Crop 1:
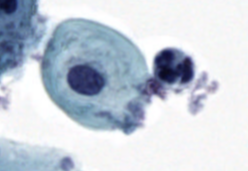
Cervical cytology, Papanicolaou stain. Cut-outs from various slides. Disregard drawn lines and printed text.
Finding: parabasal cell(s)
Category: normal cellular component
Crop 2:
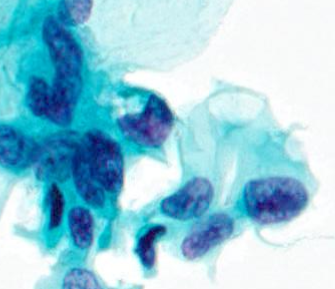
Finding: ASC-H
Category: epithelial cell abnormality, squamous
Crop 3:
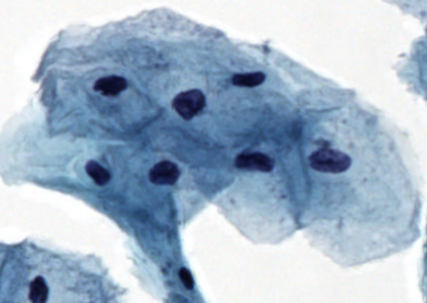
Finding: intermediate squamous cell(s)
Category: normal cellular component
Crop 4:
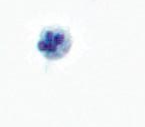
Finding: polymorphonuclear neutrophil(s)
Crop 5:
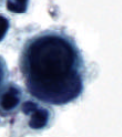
Finding: ASC-H
Category: epithelial cell abnormality, squamous
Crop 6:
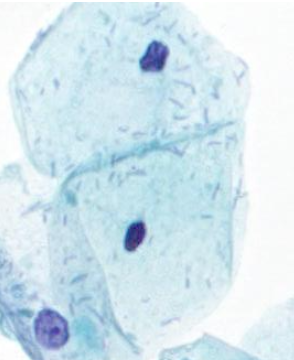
Finding: superficial squamous cell(s)
Category: normal cellular component